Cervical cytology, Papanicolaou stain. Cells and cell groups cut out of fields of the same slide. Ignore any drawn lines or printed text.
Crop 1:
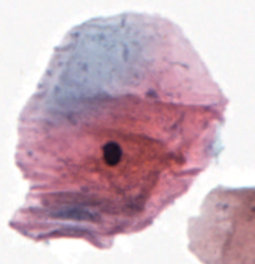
Read as superficial squamous cell(s).
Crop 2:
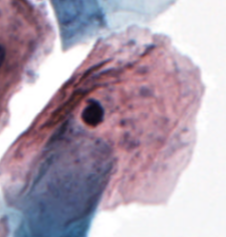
Interpretation: superficial squamous cell(s).
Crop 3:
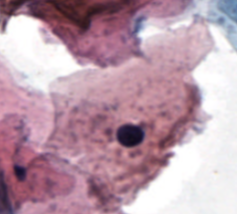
Interpretation: superficial squamous cell(s).
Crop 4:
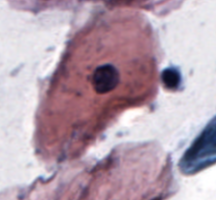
Superficial squamous cell(s).
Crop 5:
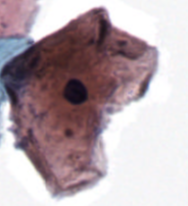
Superficial squamous cell(s).